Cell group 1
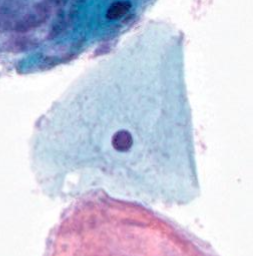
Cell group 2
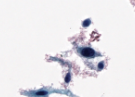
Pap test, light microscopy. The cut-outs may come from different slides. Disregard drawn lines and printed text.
Cell group 1: superficial squamous cell(s)
Cell group 2: HSIL